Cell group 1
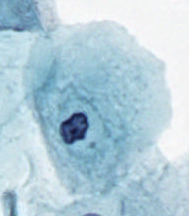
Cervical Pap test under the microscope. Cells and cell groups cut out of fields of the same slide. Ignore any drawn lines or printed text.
{"finding": "intermediate squamous cell(s)", "category": "normal cellular component"}
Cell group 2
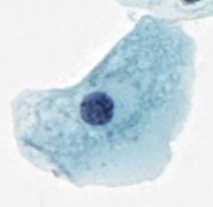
{"finding": "intermediate squamous cell(s)", "category": "normal cellular component"}
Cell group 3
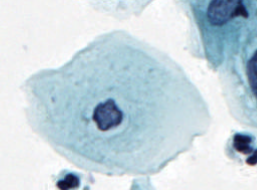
{"finding": "intermediate squamous cell(s)", "category": "normal cellular component"}